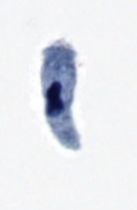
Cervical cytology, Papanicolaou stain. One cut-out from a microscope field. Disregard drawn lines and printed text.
The finding here is endocervical cell(s).